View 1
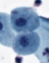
Cervical Pap test under the microscope.
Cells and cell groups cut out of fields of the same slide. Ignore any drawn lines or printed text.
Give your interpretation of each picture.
Read as squamous metaplasia.
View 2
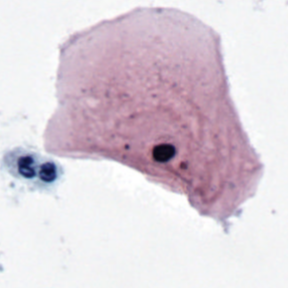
Superficial squamous cell(s).
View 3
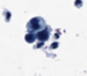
This shows ASC-H.
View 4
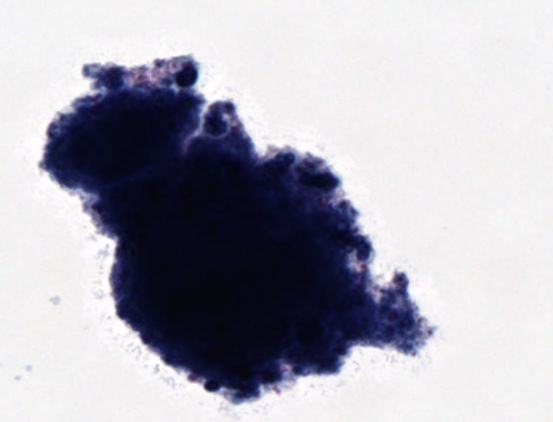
Bacteria morphologically consistent with Actinomyces spp.
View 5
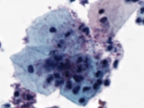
Shift in flora suggestive of bacterial vaginosis.
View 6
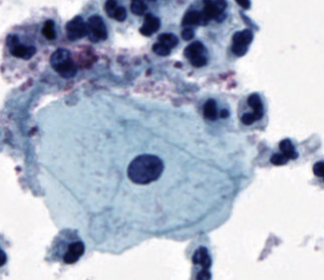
Intermediate squamous cell(s).
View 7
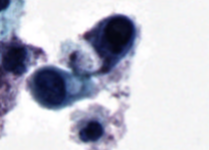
Interpretation: ASC-H.
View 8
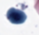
Squamous metaplasia. Category: non-neoplastic finding.